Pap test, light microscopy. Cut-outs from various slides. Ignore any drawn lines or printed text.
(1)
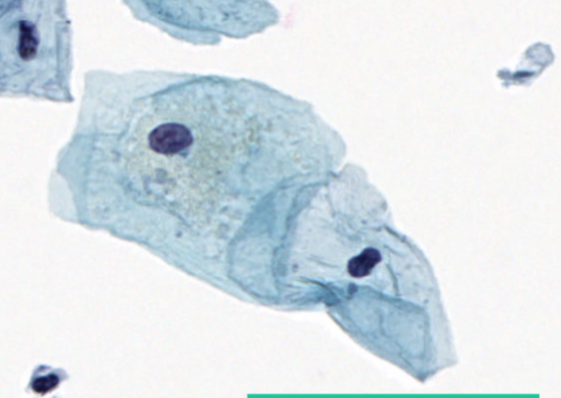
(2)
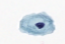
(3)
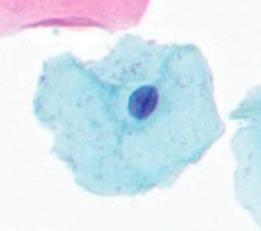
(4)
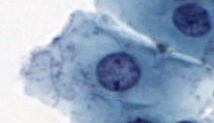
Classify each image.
Image 1: intermediate squamous cell(s)
Image 2: squamous metaplasia
Image 3: intermediate squamous cell(s)
Image 4: intermediate squamous cell(s)